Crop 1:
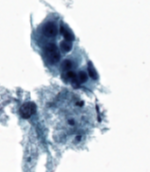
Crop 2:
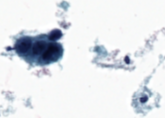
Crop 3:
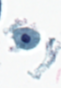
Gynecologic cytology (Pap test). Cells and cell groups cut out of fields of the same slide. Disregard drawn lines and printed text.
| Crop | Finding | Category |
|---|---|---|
| 1 | atypical endocervical cells, not otherwise specified | epithelial cell abnormality, glandular |
| 2 | atypical endocervical cells, not otherwise specified | epithelial cell abnormality, glandular |
| 3 | parabasal cell(s) | normal cellular component |